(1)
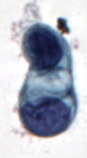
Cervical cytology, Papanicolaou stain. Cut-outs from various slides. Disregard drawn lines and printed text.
{"finding": "atypical glandular cells, NOS", "category": "epithelial cell abnormality, glandular"}
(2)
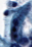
{"finding": "endocervical cell(s)", "category": "normal cellular component"}
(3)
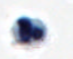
{"finding": "neutrophil(s)"}
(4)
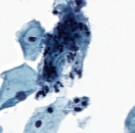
{"finding": "neutrophil(s)"}
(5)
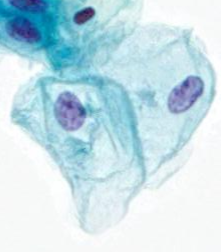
{"finding": "intermediate squamous cell(s)", "category": "normal cellular component"}
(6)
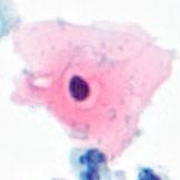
{"finding": "superficial squamous cell(s)", "category": "normal cellular component"}
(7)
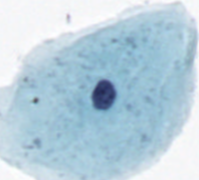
{"finding": "superficial squamous cell(s)", "category": "normal cellular component"}
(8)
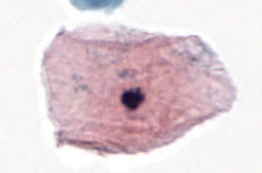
{"finding": "superficial squamous cell(s)", "category": "normal cellular component"}